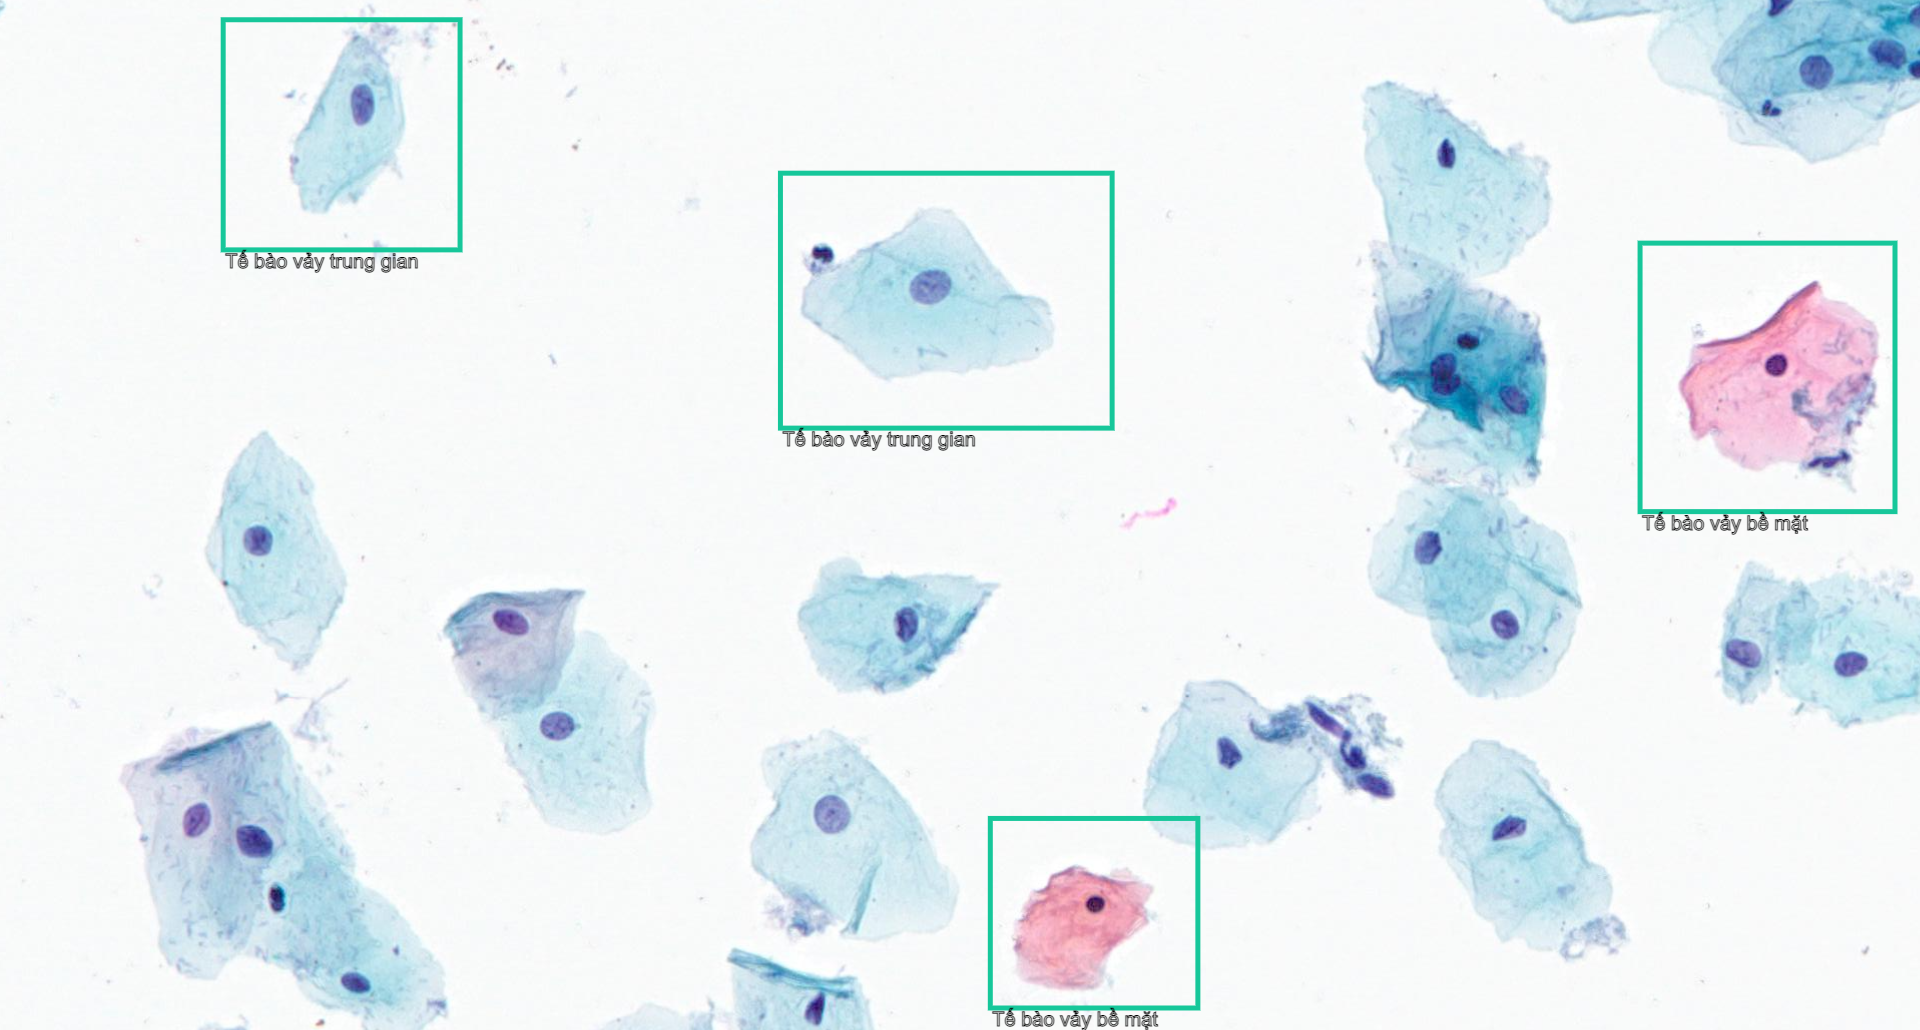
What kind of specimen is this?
Cervical Pap test under the microscope.
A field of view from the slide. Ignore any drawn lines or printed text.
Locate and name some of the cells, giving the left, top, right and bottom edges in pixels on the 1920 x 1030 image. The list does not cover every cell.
Intermediate squamous cell(s) at left=223, top=20, right=460, bottom=250
Intermediate squamous cell(s) at left=392, top=568, right=708, bottom=857
Intermediate squamous cell(s) at left=726, top=735, right=977, bottom=979
Intermediate squamous cell(s) at left=780, top=173, right=1112, bottom=428
Superficial squamous cell(s) at left=990, top=818, right=1198, bottom=1008
Intermediate squamous cell(s) at left=1351, top=462, right=1620, bottom=735
Superficial squamous cell(s) at left=1640, top=243, right=1895, bottom=512